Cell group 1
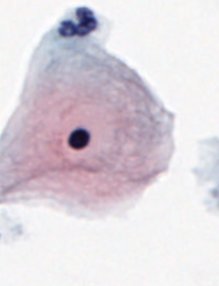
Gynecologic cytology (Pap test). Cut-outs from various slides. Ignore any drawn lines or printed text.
The finding here is superficial squamous cell(s).
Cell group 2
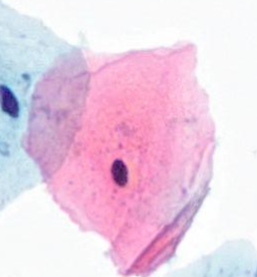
Interpretation: superficial squamous cell(s).
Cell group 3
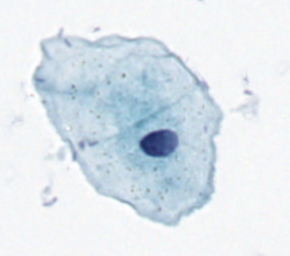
Intermediate squamous cell(s).
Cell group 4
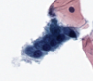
The finding here is endocervical glandular cell(s).